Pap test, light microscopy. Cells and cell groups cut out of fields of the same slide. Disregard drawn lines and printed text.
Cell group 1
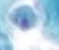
{"finding": "Trichomonas vaginalis", "category": "organism"}
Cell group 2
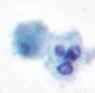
{"finding": "Trichomonas vaginalis", "category": "organism"}
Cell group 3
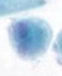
{"finding": "Trichomonas vaginalis", "category": "organism"}